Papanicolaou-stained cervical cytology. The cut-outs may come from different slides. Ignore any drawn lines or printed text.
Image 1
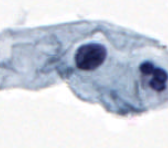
Seen here: intermediate squamous cell(s) (category: normal cellular component).
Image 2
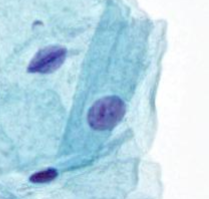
Read as intermediate squamous cell(s).
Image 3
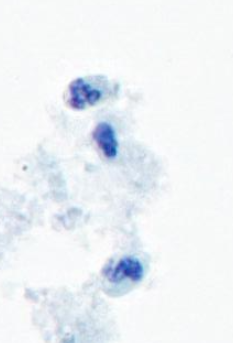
Interpretation: polymorphonuclear neutrophil(s).
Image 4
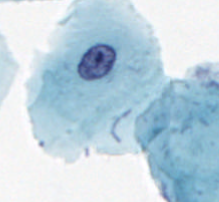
The finding here is intermediate squamous cell(s).
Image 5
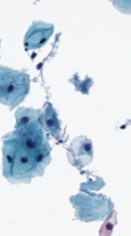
Seen here: Candida spp. (category: organism).
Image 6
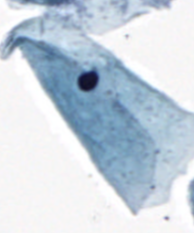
Superficial squamous cell(s).